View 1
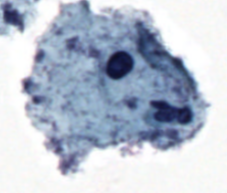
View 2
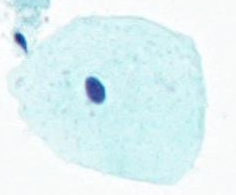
Cervical cytology, Papanicolaou stain.
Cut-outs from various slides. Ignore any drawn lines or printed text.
View 1: intermediate squamous cell(s)
View 2: superficial squamous cell(s)